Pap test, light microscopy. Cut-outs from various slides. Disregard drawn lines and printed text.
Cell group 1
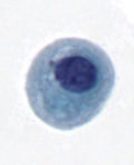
{"finding": "parabasal cell(s)", "category": "normal cellular component"}
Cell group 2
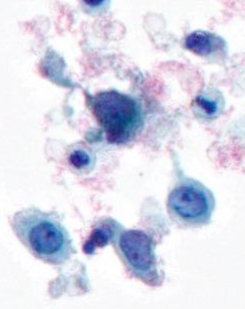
{"finding": "HSIL", "category": "epithelial cell abnormality, squamous"}
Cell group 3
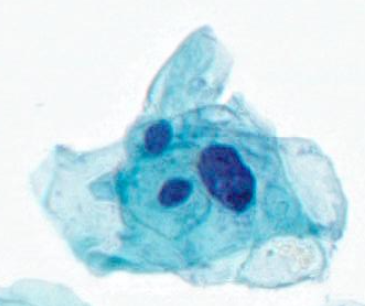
{"finding": "LSIL", "category": "epithelial cell abnormality, squamous"}
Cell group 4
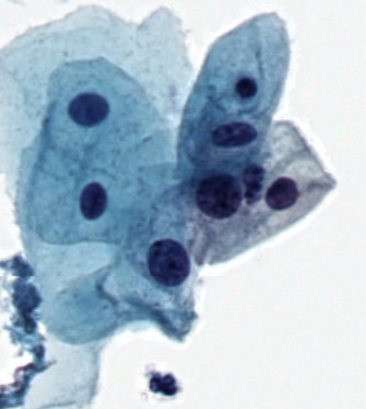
{"finding": "ASC-US", "category": "epithelial cell abnormality, squamous"}
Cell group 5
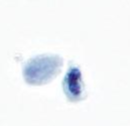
{"finding": "Trichomonas vaginalis", "category": "organism"}